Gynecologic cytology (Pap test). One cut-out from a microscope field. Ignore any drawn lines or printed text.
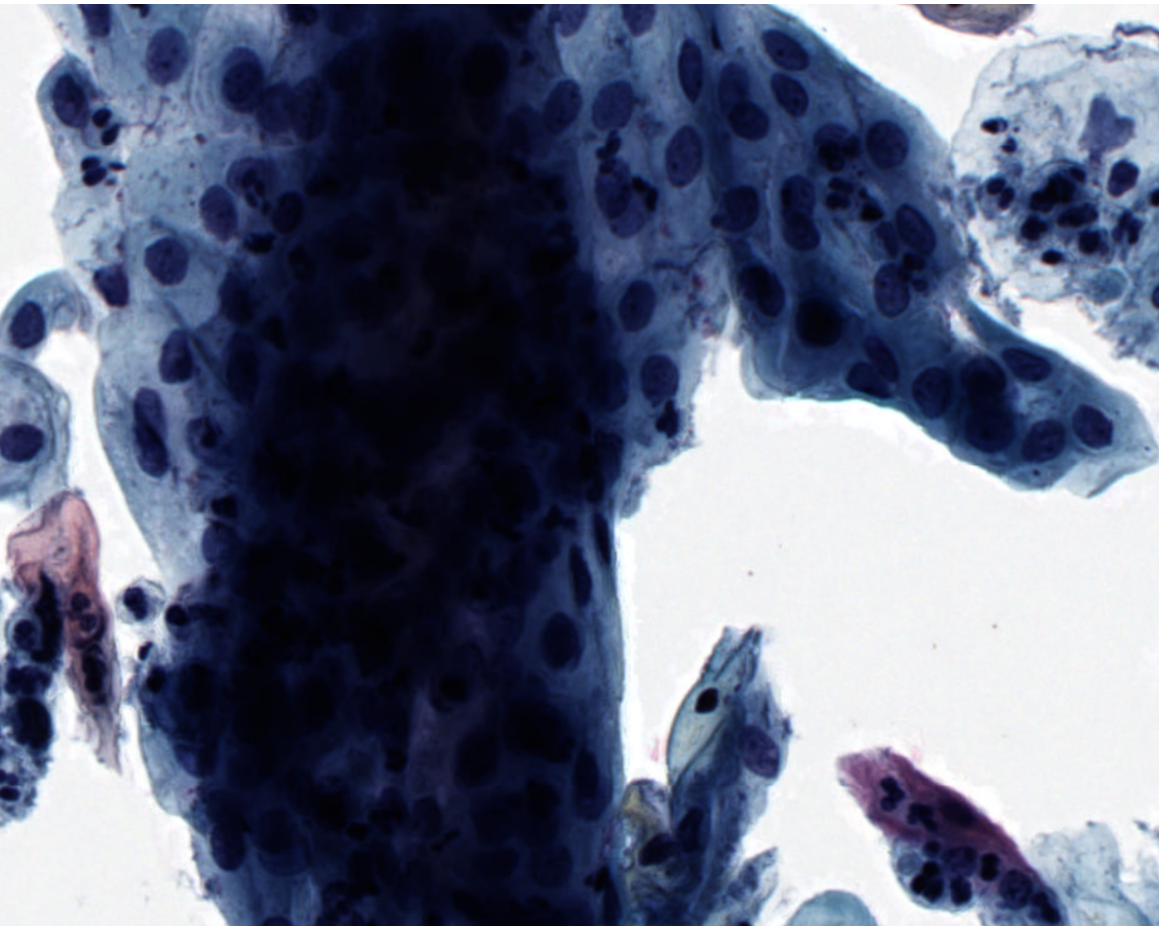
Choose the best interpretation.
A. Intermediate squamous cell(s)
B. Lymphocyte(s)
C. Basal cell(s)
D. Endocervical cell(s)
A. Intermediate squamous cell(s)